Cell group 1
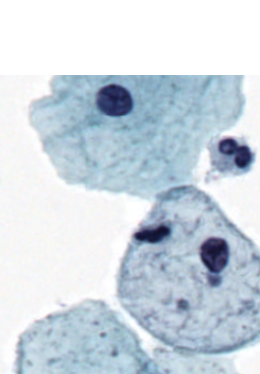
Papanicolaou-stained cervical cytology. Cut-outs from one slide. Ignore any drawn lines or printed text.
Finding: intermediate squamous cell(s)
Category: normal cellular component
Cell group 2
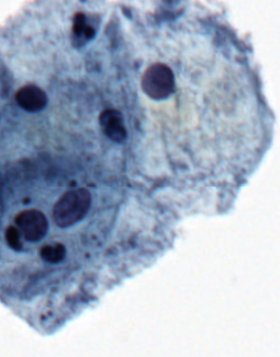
Finding: Gardnerella vaginalis (shift in flora suggestive of bacterial vaginosis)
Category: organism
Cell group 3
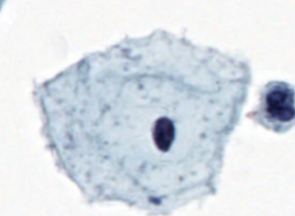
Finding: superficial squamous cell(s)
Category: normal cellular component